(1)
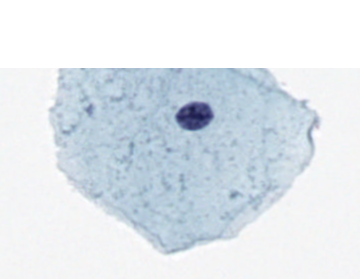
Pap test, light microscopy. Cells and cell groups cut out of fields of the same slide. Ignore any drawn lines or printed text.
Intermediate squamous cell(s).
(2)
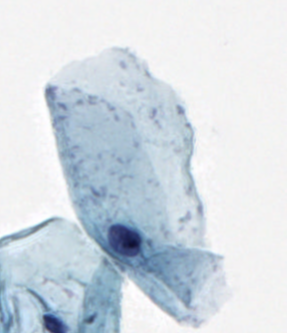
This shows intermediate squamous cell(s).
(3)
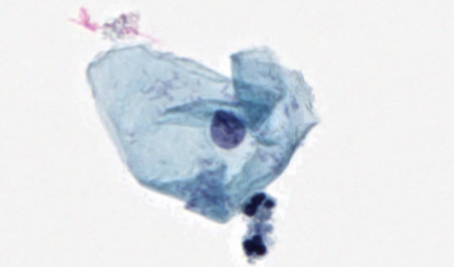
Read as intermediate squamous cell(s).
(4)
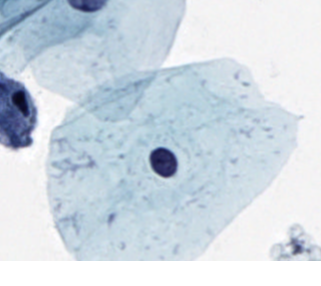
The finding here is intermediate squamous cell(s).
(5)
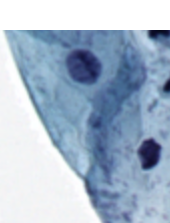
Intermediate squamous cell(s).
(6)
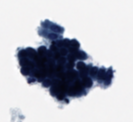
Interpretation: endocervical cell(s).
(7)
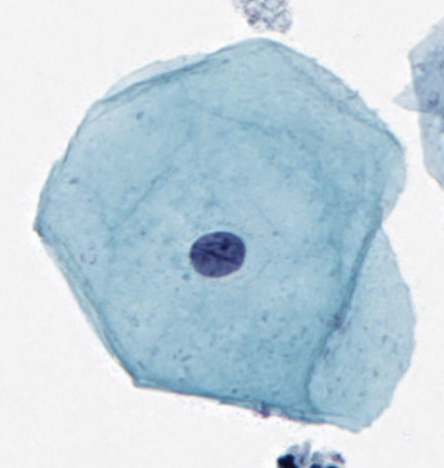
The finding here is intermediate squamous cell(s).
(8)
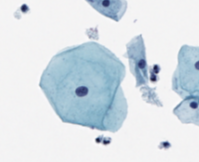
Intermediate squamous cell(s).